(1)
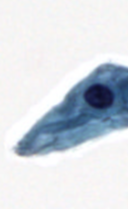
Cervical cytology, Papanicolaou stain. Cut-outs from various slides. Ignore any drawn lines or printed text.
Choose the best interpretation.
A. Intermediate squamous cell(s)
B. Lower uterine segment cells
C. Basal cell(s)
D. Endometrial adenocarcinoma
A. Intermediate squamous cell(s)
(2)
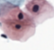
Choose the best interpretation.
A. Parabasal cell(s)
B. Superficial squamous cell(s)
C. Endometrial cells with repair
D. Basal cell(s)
B. Superficial squamous cell(s)